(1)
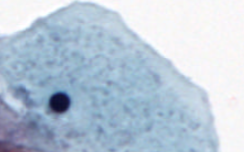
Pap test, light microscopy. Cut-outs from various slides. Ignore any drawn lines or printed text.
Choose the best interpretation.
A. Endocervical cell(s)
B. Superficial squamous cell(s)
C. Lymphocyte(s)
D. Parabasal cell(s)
B. Superficial squamous cell(s)
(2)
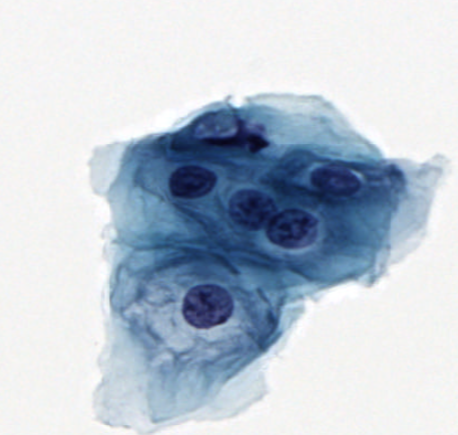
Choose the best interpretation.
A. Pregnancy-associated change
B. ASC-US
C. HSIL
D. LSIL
B. ASC-US